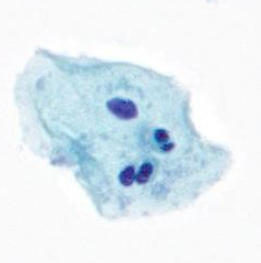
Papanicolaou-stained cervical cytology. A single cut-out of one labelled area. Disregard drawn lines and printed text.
Interpretation: intermediate squamous cell(s).